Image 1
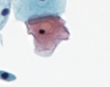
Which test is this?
Cervical cytology, Papanicolaou stain.
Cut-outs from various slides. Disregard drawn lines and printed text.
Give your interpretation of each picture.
The finding here is superficial squamous cell(s).
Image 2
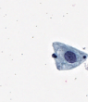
Squamous metaplasia.
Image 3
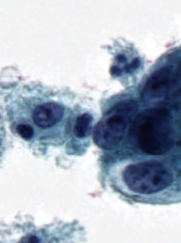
Read as high-grade squamous intraepithelial lesion (HSIL).
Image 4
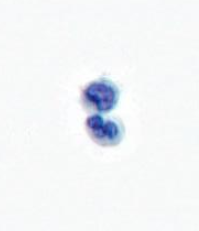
Neutrophil(s).
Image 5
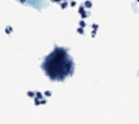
This shows Actinomyces spp.